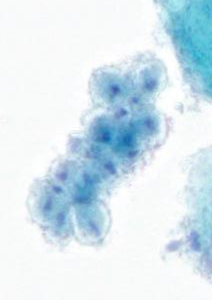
Cervical cytology, Papanicolaou stain.
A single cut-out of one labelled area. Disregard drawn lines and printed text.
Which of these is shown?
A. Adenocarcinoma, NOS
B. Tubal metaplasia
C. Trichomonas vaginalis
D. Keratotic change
C. Trichomonas vaginalis